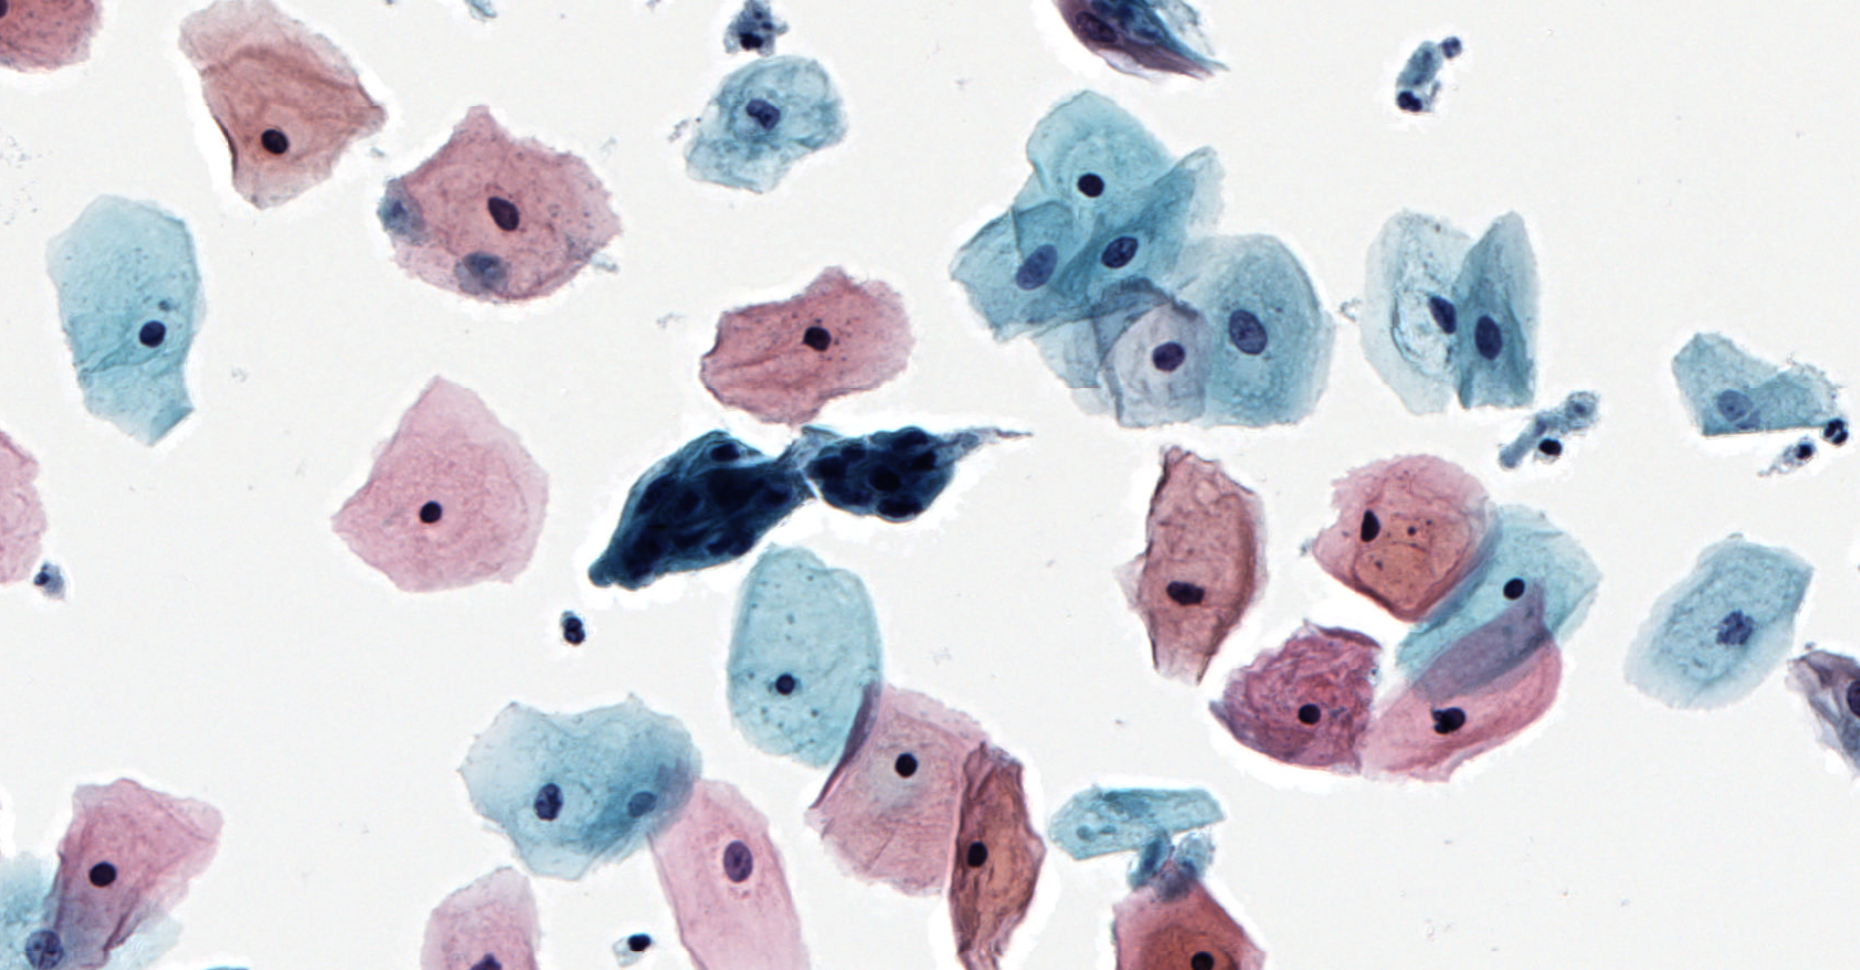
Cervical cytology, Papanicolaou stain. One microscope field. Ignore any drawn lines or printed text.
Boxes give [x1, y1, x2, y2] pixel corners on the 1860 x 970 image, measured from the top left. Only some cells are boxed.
- [13, 201, 251, 482]: superficial squamous cell(s)
- [22, 755, 260, 957]: superficial squamous cell(s)
- [174, 6, 423, 217]: superficial squamous cell(s)
- [298, 375, 575, 635]: superficial squamous cell(s)
- [421, 101, 624, 339]: superficial squamous cell(s)
- [450, 678, 697, 918]: intermediate squamous cell(s)
- [805, 706, 1059, 927]: superficial squamous cell(s)
- [957, 77, 1253, 323]: intermediate squamous cell(s)
- [1276, 448, 1516, 645]: superficial squamous cell(s)
- [1328, 194, 1645, 425]: intermediate squamous cell(s)
- [1613, 520, 1860, 778]: intermediate squamous cell(s)